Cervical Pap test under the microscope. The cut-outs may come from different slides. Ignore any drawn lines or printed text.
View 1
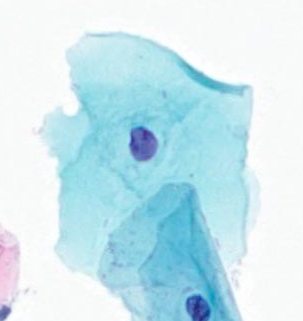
{"finding": "intermediate squamous cell(s)", "category": "normal cellular component"}
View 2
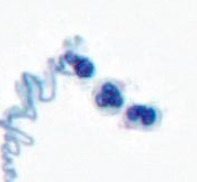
{"finding": "neutrophil(s)"}
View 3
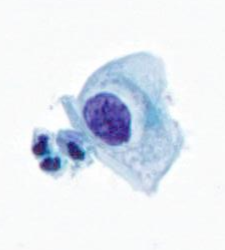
{"finding": "LSIL", "category": "epithelial cell abnormality, squamous"}
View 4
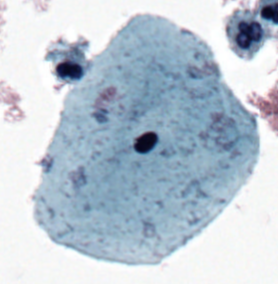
{"finding": "intermediate squamous cell(s)", "category": "normal cellular component"}
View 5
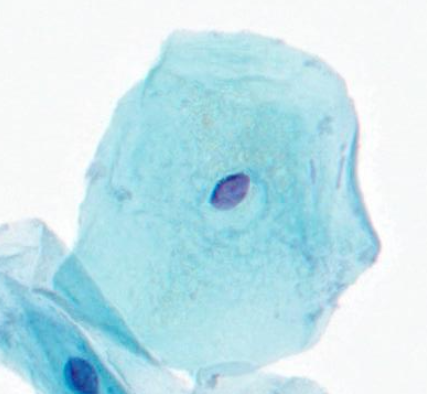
{"finding": "superficial squamous cell(s)", "category": "normal cellular component"}
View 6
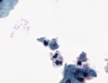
{"finding": "Trichomonas vaginalis", "category": "organism"}